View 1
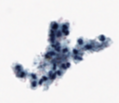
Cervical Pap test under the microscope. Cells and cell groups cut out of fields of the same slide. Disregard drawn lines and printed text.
{"finding": "neutrophil(s)"}
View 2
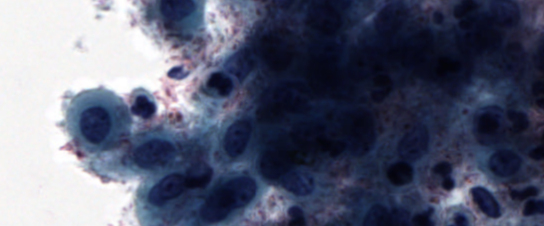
{"finding": "parabasal cell(s)", "category": "normal cellular component"}
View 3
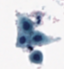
{"finding": "squamous metaplasia", "category": "non-neoplastic finding"}
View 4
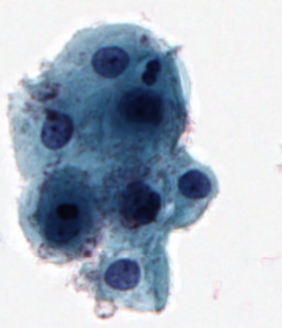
{"finding": "parabasal cell(s)", "category": "normal cellular component"}
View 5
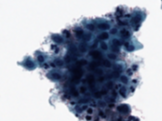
{"finding": "squamous metaplasia", "category": "non-neoplastic finding"}
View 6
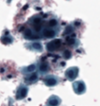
{"finding": "basal cell(s)", "category": "normal cellular component"}